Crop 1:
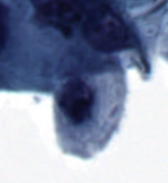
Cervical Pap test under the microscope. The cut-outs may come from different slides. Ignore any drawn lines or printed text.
This shows squamous metaplasia.
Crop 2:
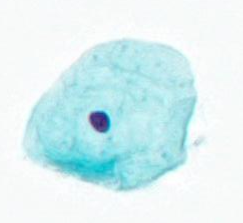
Superficial squamous cell(s). Category: normal cellular component.
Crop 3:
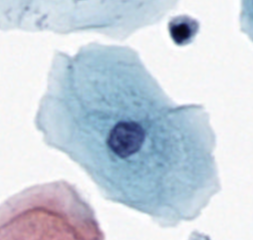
Intermediate squamous cell(s).